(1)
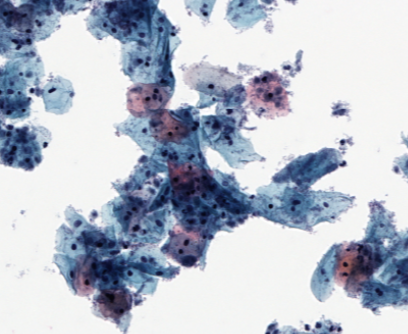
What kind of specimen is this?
Papanicolaou-stained cervical cytology.
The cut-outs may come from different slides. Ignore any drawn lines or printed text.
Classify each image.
The finding here is shift in flora suggestive of bacterial vaginosis.
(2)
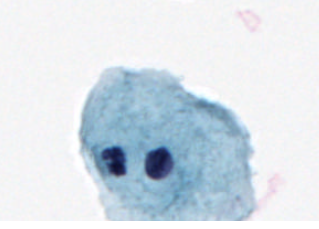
Intermediate squamous cell(s).
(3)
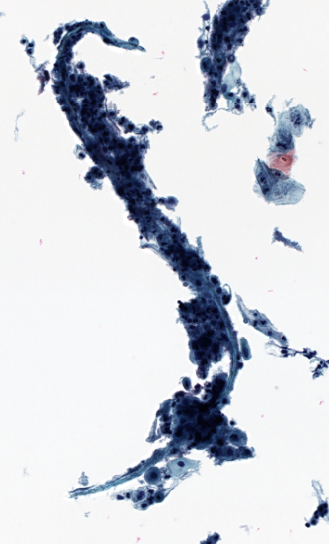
Parabasal cell(s).
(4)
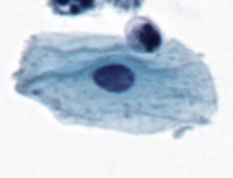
This shows intermediate squamous cell(s).
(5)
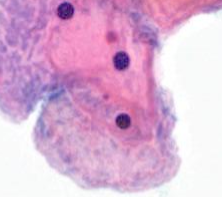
Interpretation: superficial squamous cell(s).